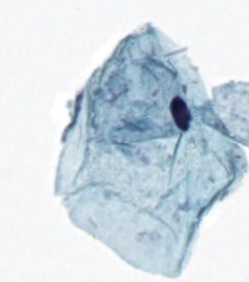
Cervical cytology, Papanicolaou stain.
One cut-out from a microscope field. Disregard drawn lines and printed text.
Seen here: superficial squamous cell(s) (category: normal cellular component).